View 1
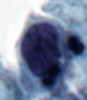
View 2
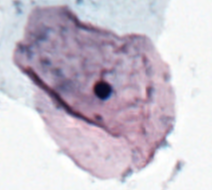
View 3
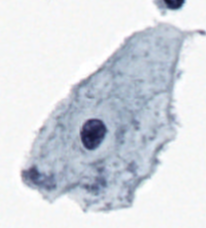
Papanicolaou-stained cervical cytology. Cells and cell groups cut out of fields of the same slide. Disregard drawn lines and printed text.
View 1: HSIL
View 2: superficial squamous cell(s)
View 3: intermediate squamous cell(s)